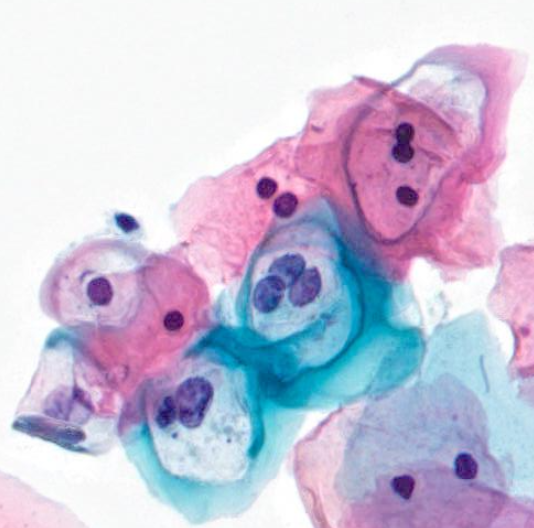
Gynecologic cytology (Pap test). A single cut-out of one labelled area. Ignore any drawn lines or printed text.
Interpretation: LSIL.